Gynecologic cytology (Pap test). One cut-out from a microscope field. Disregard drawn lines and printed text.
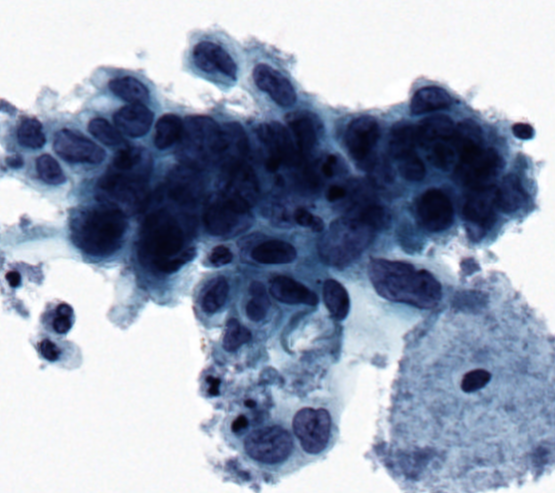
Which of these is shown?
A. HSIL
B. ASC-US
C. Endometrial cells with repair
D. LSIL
A. HSIL